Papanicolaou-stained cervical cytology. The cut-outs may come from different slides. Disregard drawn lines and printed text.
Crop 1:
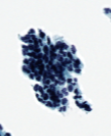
Finding: polymorphonuclear neutrophil(s)
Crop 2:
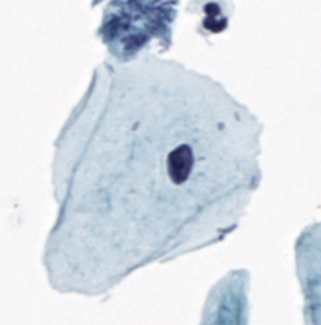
Finding: superficial squamous cell(s)
Category: normal cellular component
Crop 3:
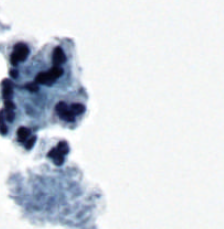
Finding: polymorphonuclear neutrophil(s)
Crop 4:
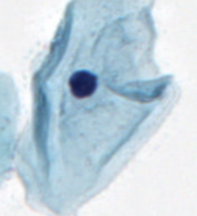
Finding: superficial squamous cell(s)
Category: normal cellular component